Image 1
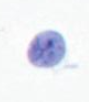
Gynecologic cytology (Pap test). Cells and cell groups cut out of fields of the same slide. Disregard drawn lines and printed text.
Lymphocyte(s).
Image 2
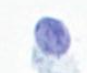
Interpretation: lymphocyte(s).
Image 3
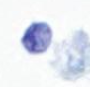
This shows lymphocyte(s).
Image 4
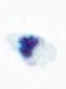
Read as polymorphonuclear neutrophil(s).